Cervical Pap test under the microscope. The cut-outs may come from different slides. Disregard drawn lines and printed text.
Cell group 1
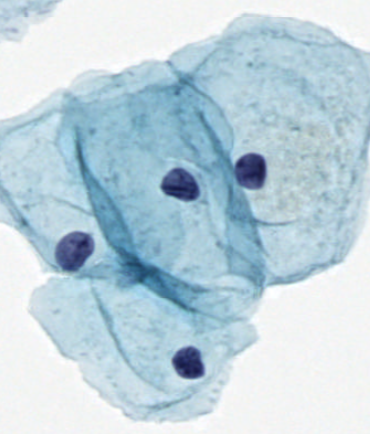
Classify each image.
This shows intermediate squamous cell(s).
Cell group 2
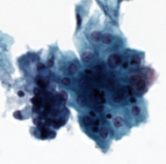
This shows atypical squamous cells of undetermined significance (ASC-US).
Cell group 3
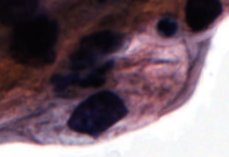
Interpretation: LSIL.